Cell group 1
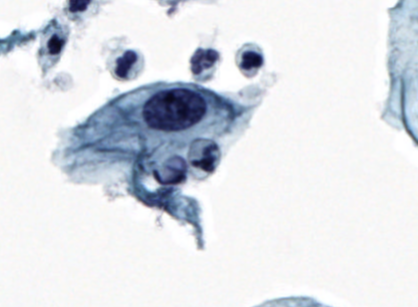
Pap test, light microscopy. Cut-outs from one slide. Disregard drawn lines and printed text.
Finding: low-grade squamous intraepithelial lesion (LSIL)
Category: epithelial cell abnormality, squamous
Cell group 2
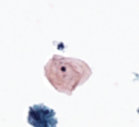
Finding: superficial squamous cell(s)
Category: normal cellular component
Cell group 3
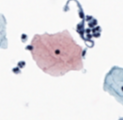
Finding: superficial squamous cell(s)
Category: normal cellular component